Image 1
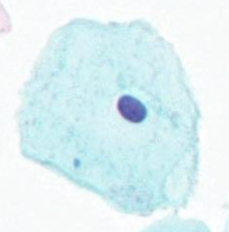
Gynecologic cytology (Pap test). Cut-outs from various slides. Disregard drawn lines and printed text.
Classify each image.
This shows intermediate squamous cell(s).
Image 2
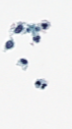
The finding here is polymorphonuclear neutrophil(s).
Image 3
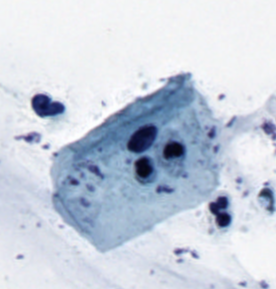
Read as superficial squamous cell(s).
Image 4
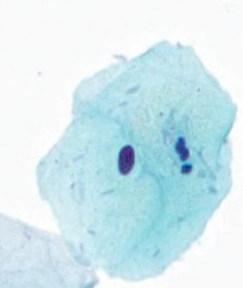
Seen here: superficial squamous cell(s) (category: normal cellular component).
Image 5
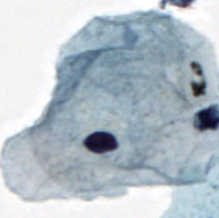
Intermediate squamous cell(s). Category: normal cellular component.
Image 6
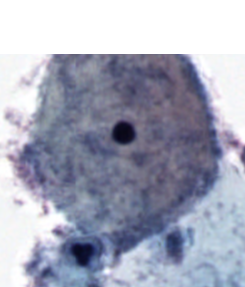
Seen here: Gardnerella vaginalis (shift in flora suggestive of bacterial vaginosis) (category: organism).